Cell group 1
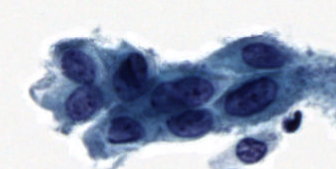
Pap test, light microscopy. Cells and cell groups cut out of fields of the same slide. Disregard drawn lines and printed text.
Read as high-grade squamous intraepithelial lesion (HSIL).
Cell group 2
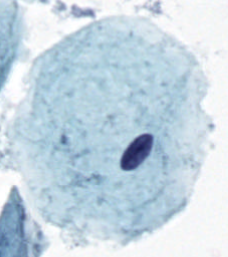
Intermediate squamous cell(s). Category: normal cellular component.
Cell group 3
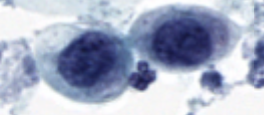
Interpretation: high-grade squamous intraepithelial lesion (HSIL).
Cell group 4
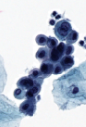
This shows high-grade squamous intraepithelial lesion (HSIL).
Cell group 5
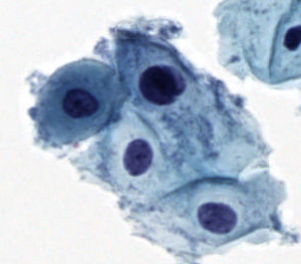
Interpretation: low-grade squamous intraepithelial lesion (LSIL).
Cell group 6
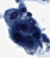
ASC-H. Category: epithelial cell abnormality, squamous.